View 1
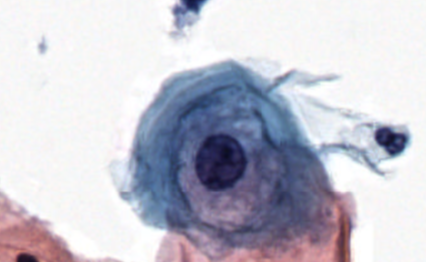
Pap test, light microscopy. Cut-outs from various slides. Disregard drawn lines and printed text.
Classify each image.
The finding here is LSIL.
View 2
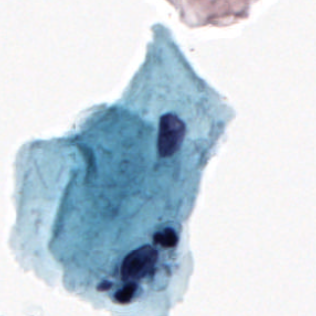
Seen here: intermediate squamous cell(s) (category: normal cellular component).
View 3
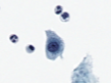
The finding here is parabasal cell(s).
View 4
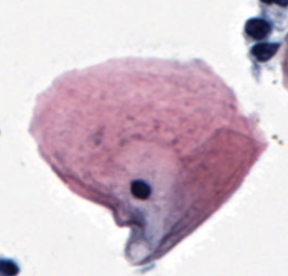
Read as superficial squamous cell(s).
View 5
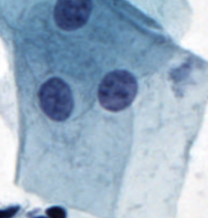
Seen here: intermediate squamous cell(s) (category: normal cellular component).
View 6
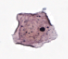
Seen here: superficial squamous cell(s) (category: normal cellular component).
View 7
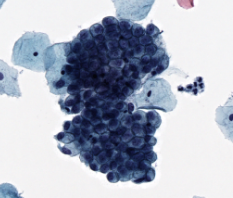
Seen here: endocervical cell(s) (category: normal cellular component).
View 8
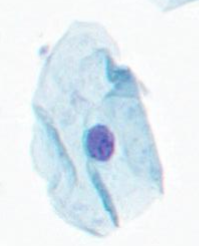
Seen here: atypical squamous cells of undetermined significance (ASC-US) (category: epithelial cell abnormality, squamous).